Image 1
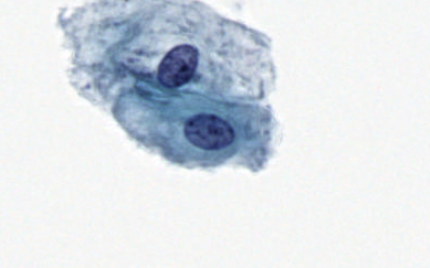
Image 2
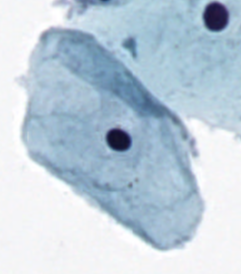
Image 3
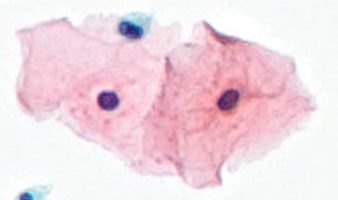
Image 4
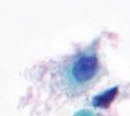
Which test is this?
Papanicolaou-stained cervical cytology.
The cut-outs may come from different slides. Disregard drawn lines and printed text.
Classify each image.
Image 1: intermediate squamous cell(s)
Image 2: superficial squamous cell(s)
Image 3: superficial squamous cell(s)
Image 4: squamous metaplasia